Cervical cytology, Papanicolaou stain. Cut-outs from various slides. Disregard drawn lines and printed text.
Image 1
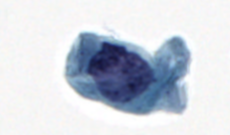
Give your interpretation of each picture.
ASC-H.
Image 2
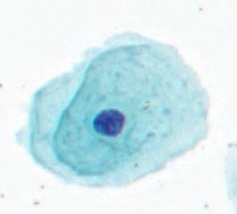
The finding here is intermediate squamous cell(s).
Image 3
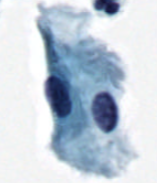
Intermediate squamous cell(s).
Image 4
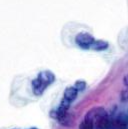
Polymorphonuclear neutrophil(s).
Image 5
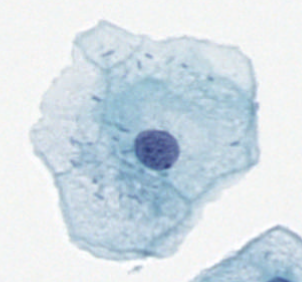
Interpretation: intermediate squamous cell(s).
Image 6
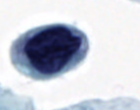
Seen here: HSIL (category: epithelial cell abnormality, squamous).
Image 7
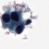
This shows atypical glandular cells, NOS.
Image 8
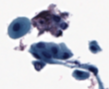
The finding here is squamous metaplasia.